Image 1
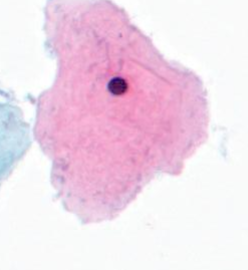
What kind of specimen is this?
Pap test, light microscopy.
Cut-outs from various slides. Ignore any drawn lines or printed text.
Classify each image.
Superficial squamous cell(s).
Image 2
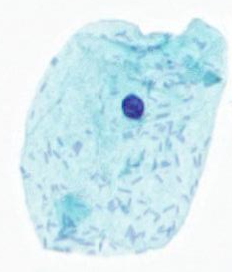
This shows superficial squamous cell(s).